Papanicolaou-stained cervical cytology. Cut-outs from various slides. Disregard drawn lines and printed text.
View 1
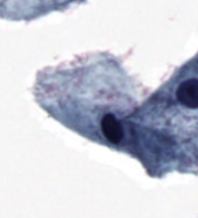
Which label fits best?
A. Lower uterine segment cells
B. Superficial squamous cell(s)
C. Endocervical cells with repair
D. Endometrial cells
B. Superficial squamous cell(s)
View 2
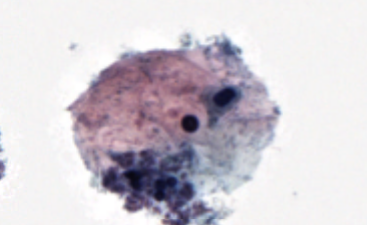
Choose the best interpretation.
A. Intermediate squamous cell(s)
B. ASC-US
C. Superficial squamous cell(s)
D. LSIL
C. Superficial squamous cell(s)